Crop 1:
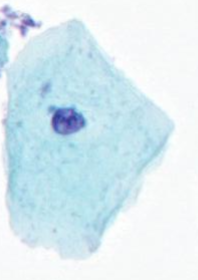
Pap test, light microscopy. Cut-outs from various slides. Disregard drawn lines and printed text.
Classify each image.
Intermediate squamous cell(s). Category: normal cellular component.
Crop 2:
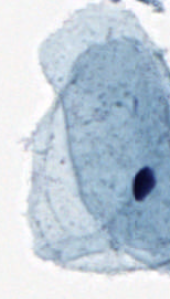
Interpretation: superficial squamous cell(s).
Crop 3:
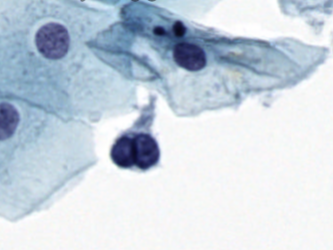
Seen here: intermediate squamous cell(s) (category: normal cellular component).
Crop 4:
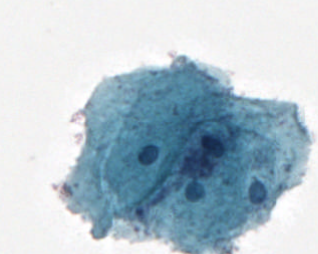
This shows intermediate squamous cell(s).
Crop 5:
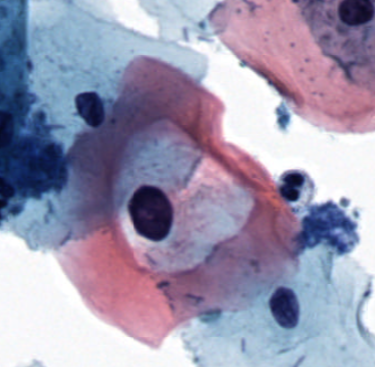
Read as low-grade squamous intraepithelial lesion (LSIL).
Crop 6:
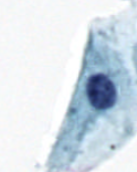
Seen here: intermediate squamous cell(s) (category: normal cellular component).
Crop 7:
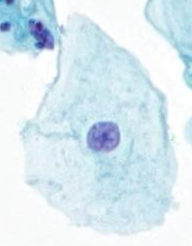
Intermediate squamous cell(s). Category: normal cellular component.
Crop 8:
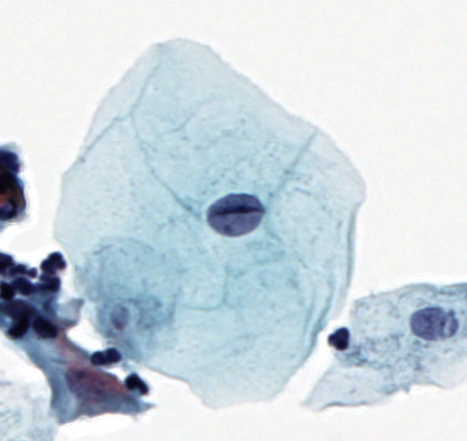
Intermediate squamous cell(s). Category: normal cellular component.